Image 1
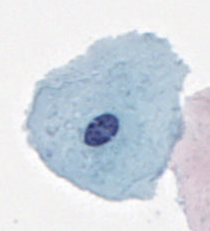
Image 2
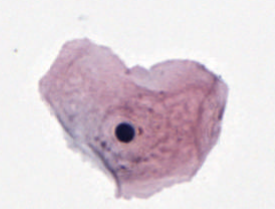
Cervical cytology, Papanicolaou stain.
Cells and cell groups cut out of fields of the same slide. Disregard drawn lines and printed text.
Image 1: intermediate squamous cell(s)
Image 2: superficial squamous cell(s)